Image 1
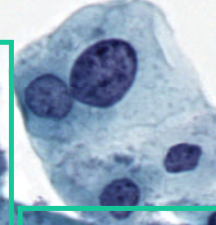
Cervical cytology, Papanicolaou stain.
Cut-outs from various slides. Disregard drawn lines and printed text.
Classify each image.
Low-grade squamous intraepithelial lesion (LSIL).
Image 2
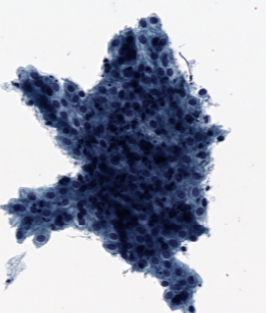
Seen here: parabasal cell(s) (category: normal cellular component).
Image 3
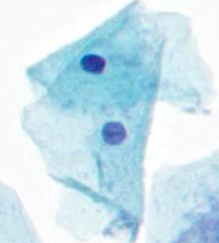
Intermediate squamous cell(s).
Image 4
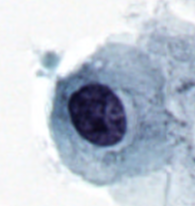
Low-grade squamous intraepithelial lesion (LSIL). Category: epithelial cell abnormality, squamous.
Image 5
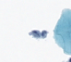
The finding here is Trichomonas vaginalis.
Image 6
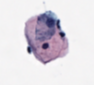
Superficial squamous cell(s). Category: normal cellular component.
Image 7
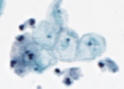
This shows superficial squamous cell(s).
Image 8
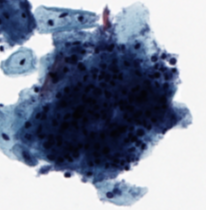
Read as neutrophil(s).